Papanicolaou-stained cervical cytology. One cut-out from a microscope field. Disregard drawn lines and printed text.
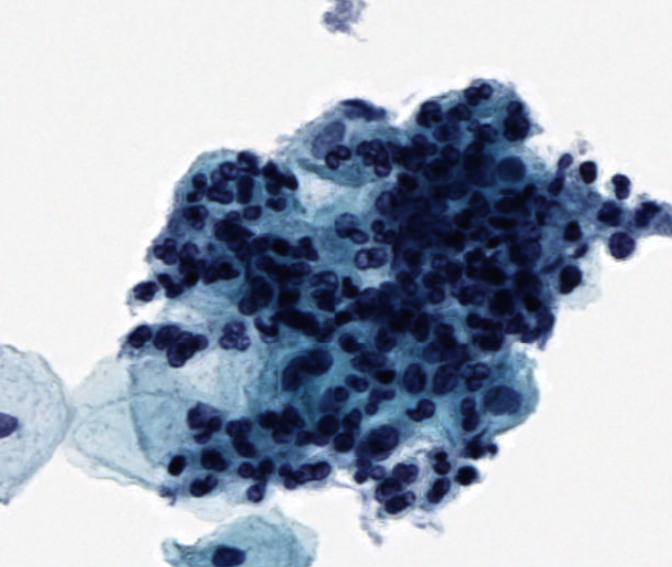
{"finding": "neutrophil(s)"}